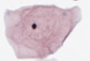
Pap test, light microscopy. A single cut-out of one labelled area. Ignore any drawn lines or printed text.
{"finding": "superficial squamous cell(s)", "category": "normal cellular component"}